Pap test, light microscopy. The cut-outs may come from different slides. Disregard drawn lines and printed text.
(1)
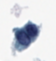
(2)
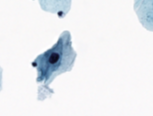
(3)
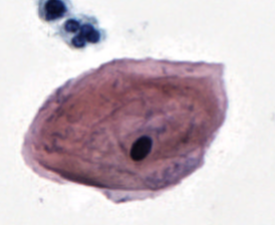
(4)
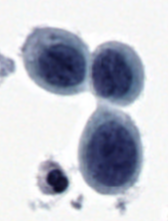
Image 1: HSIL
Image 2: LSIL
Image 3: superficial squamous cell(s)
Image 4: HSIL